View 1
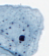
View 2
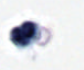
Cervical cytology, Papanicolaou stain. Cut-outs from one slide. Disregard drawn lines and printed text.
View 1: superficial squamous cell(s)
View 2: polymorphonuclear neutrophil(s)